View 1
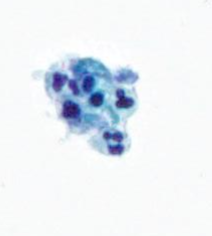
Pap test, light microscopy.
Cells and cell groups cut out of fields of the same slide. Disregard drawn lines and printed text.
Finding: neutrophil(s)
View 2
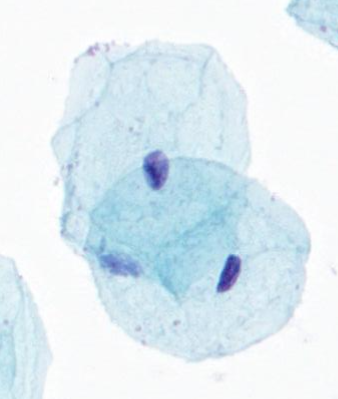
Finding: intermediate squamous cell(s)
Category: normal cellular component
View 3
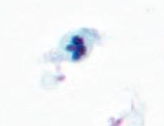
Finding: neutrophil(s)
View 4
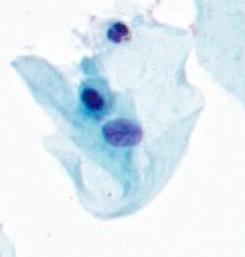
Finding: intermediate squamous cell(s)
Category: normal cellular component